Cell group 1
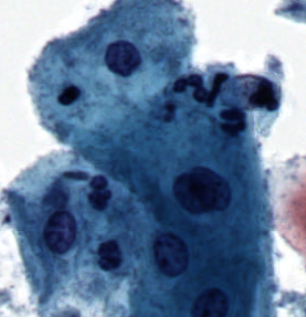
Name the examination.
Cervical Pap test under the microscope.
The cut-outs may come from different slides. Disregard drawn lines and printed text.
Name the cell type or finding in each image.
Intermediate squamous cell(s). Category: normal cellular component.
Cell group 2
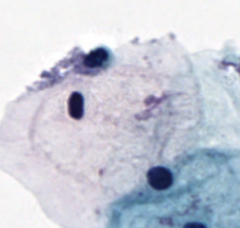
Superficial squamous cell(s).